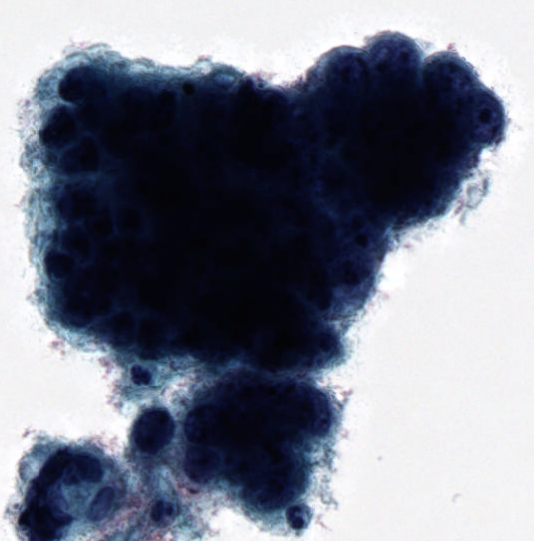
Cervical Pap test under the microscope.
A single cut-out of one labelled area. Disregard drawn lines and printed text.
Finding: adenocarcinoma, not otherwise specified
Category: epithelial cell abnormality, glandular